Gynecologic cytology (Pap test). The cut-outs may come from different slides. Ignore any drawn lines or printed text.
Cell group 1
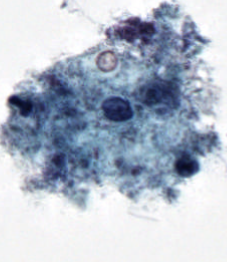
Finding: intermediate squamous cell(s)
Category: normal cellular component
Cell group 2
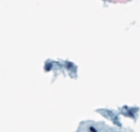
Finding: Trichomonas vaginalis
Category: organism
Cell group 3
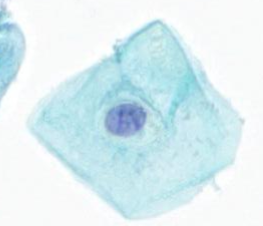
Finding: intermediate squamous cell(s)
Category: normal cellular component
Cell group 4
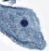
Finding: squamous cell(s) with repair
Category: non-neoplastic finding
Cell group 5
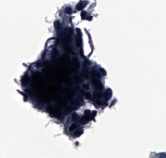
Finding: high-grade squamous intraepithelial lesion (HSIL)
Category: epithelial cell abnormality, squamous
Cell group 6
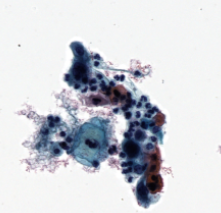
Finding: squamous cell carcinoma
Category: epithelial cell abnormality, squamous
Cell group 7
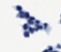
Finding: neutrophil(s)
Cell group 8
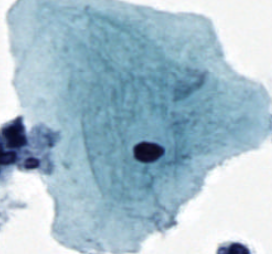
Finding: intermediate squamous cell(s)
Category: normal cellular component